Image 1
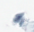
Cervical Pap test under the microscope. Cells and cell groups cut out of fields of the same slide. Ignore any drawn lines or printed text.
Interpretation: Trichomonas vaginalis.
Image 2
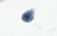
Trichomonas vaginalis.